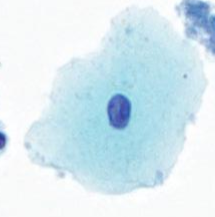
Pap test, light microscopy.
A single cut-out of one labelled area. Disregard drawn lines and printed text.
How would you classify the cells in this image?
Seen here: intermediate squamous cell(s) (category: normal cellular component).